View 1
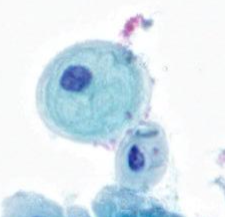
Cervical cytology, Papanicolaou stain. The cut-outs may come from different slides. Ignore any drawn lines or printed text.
The finding here is intermediate squamous cell(s).
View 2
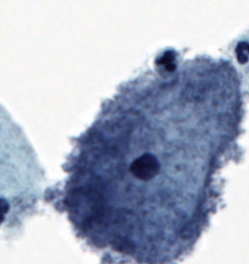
The finding here is Gardnerella vaginalis.
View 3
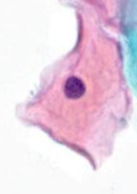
Interpretation: superficial squamous cell(s).
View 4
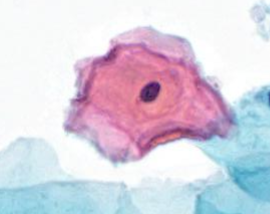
Superficial squamous cell(s).